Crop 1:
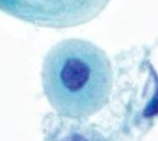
Cervical Pap test under the microscope.
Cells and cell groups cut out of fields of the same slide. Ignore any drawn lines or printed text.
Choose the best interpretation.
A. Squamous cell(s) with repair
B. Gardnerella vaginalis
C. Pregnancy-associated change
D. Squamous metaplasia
D. Squamous metaplasia
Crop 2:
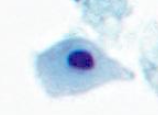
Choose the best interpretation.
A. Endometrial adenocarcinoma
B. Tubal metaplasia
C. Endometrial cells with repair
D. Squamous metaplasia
D. Squamous metaplasia